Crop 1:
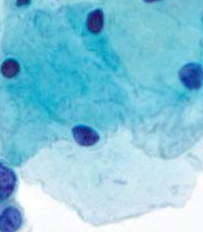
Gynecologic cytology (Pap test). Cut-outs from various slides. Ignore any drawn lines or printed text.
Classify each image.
Seen here: superficial squamous cell(s) (category: normal cellular component).
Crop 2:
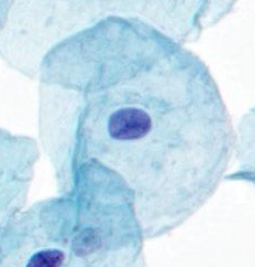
Seen here: intermediate squamous cell(s) (category: normal cellular component).
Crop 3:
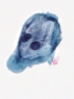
This shows ASC-US.